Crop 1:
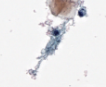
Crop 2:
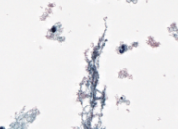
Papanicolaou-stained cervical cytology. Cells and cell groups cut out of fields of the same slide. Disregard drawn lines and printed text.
Crop 1: Candida spp.
Crop 2: Candida spp.